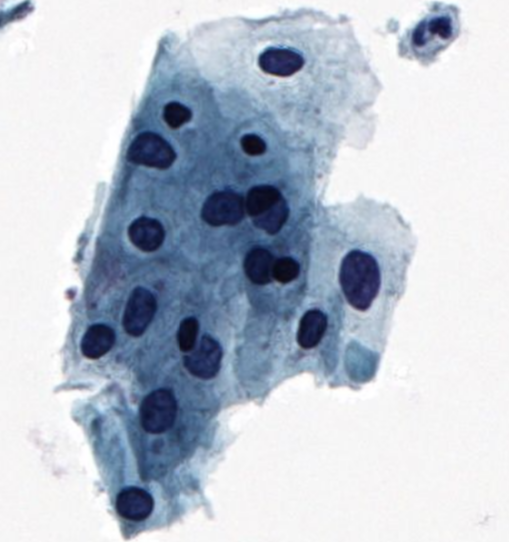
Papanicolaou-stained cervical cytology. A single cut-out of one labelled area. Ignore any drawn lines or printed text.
Seen here: LSIL (category: epithelial cell abnormality, squamous).